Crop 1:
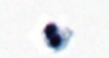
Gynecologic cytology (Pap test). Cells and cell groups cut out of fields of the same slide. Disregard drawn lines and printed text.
Read as polymorphonuclear neutrophil(s).
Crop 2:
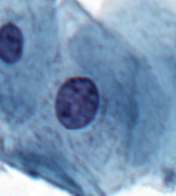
The finding here is intermediate squamous cell(s).
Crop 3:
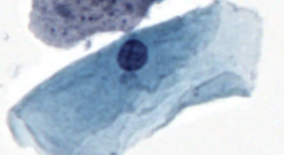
Read as intermediate squamous cell(s).